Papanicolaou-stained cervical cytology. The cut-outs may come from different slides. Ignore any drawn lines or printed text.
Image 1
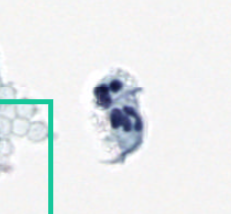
Read as polymorphonuclear neutrophil(s).
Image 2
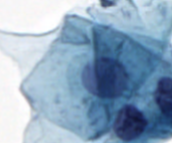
Low-grade squamous intraepithelial lesion (LSIL).
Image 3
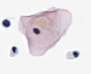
Interpretation: superficial squamous cell(s).
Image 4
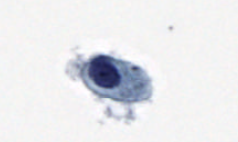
This shows atypical squamous cells of undetermined significance (ASC-US).
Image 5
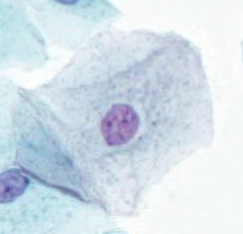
The finding here is intermediate squamous cell(s).